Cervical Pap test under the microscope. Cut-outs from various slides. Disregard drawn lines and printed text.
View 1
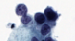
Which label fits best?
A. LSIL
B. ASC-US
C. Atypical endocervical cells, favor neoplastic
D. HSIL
D. HSIL
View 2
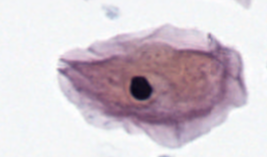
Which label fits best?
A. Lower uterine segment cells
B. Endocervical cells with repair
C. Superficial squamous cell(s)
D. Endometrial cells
C. Superficial squamous cell(s)
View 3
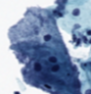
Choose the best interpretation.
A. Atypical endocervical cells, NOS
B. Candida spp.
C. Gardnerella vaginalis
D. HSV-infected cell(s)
C. Gardnerella vaginalis